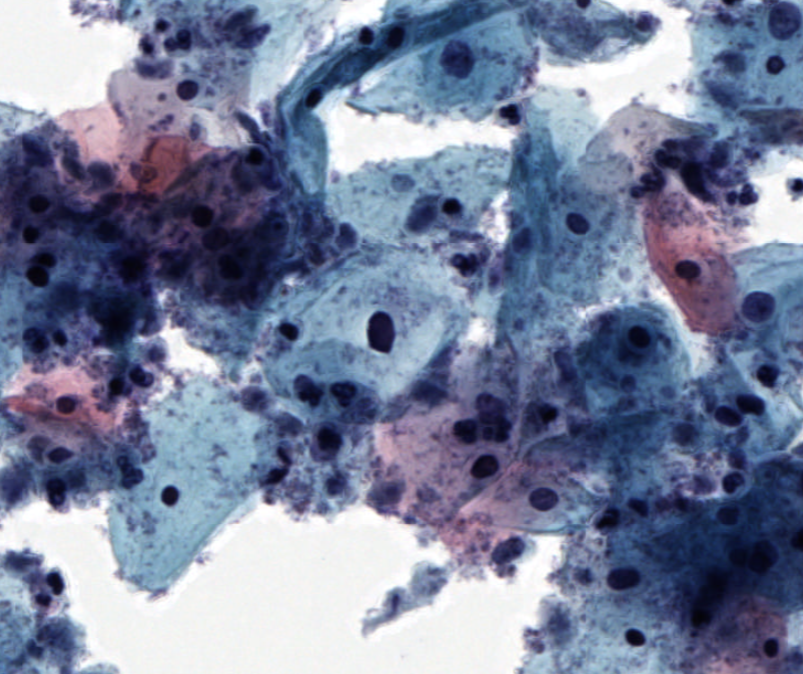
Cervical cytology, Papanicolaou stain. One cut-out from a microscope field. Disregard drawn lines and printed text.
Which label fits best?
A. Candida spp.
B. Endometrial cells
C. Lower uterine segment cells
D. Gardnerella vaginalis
D. Gardnerella vaginalis